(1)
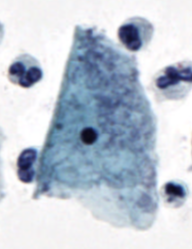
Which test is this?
Pap test, light microscopy.
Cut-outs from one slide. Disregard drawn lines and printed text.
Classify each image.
Superficial squamous cell(s).
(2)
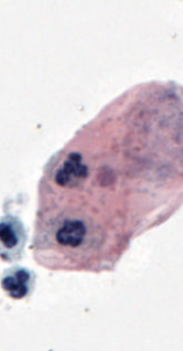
This shows superficial squamous cell(s).
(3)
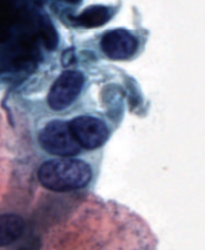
Read as high-grade squamous intraepithelial lesion (HSIL).
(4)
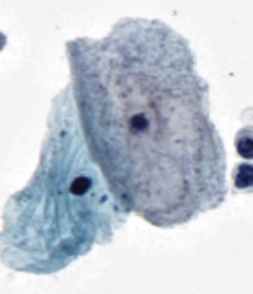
Read as superficial squamous cell(s).
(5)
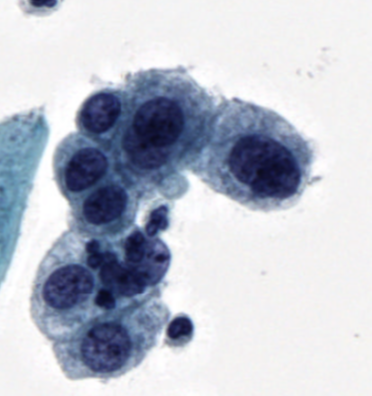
Seen here: atypical squamous cells, cannot exclude HSIL (ASC-H) (category: epithelial cell abnormality, squamous).
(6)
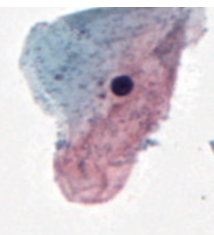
Seen here: superficial squamous cell(s) (category: normal cellular component).
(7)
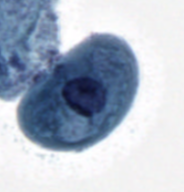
Squamous metaplasia. Category: non-neoplastic finding.
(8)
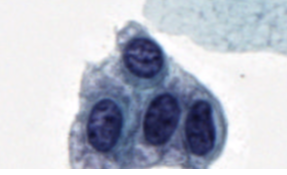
The finding here is high-grade squamous intraepithelial lesion (HSIL).